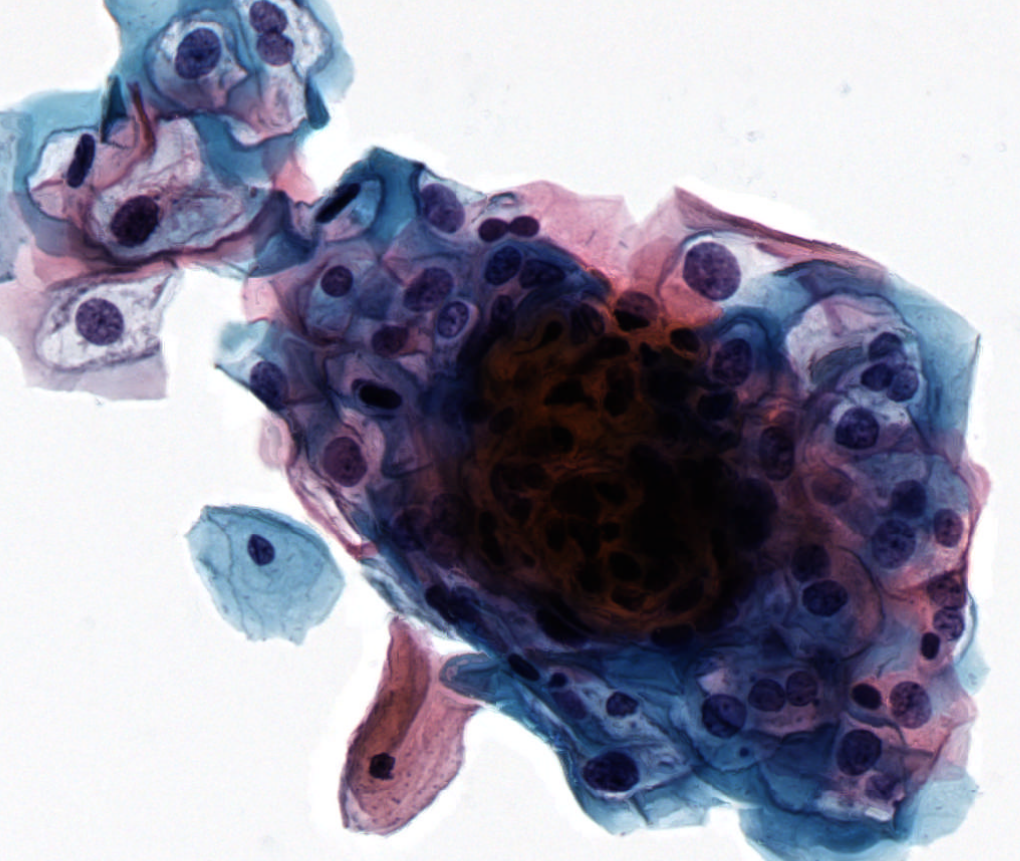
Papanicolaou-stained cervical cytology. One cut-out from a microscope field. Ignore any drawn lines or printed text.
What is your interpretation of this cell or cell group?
This shows low-grade squamous intraepithelial lesion (LSIL).